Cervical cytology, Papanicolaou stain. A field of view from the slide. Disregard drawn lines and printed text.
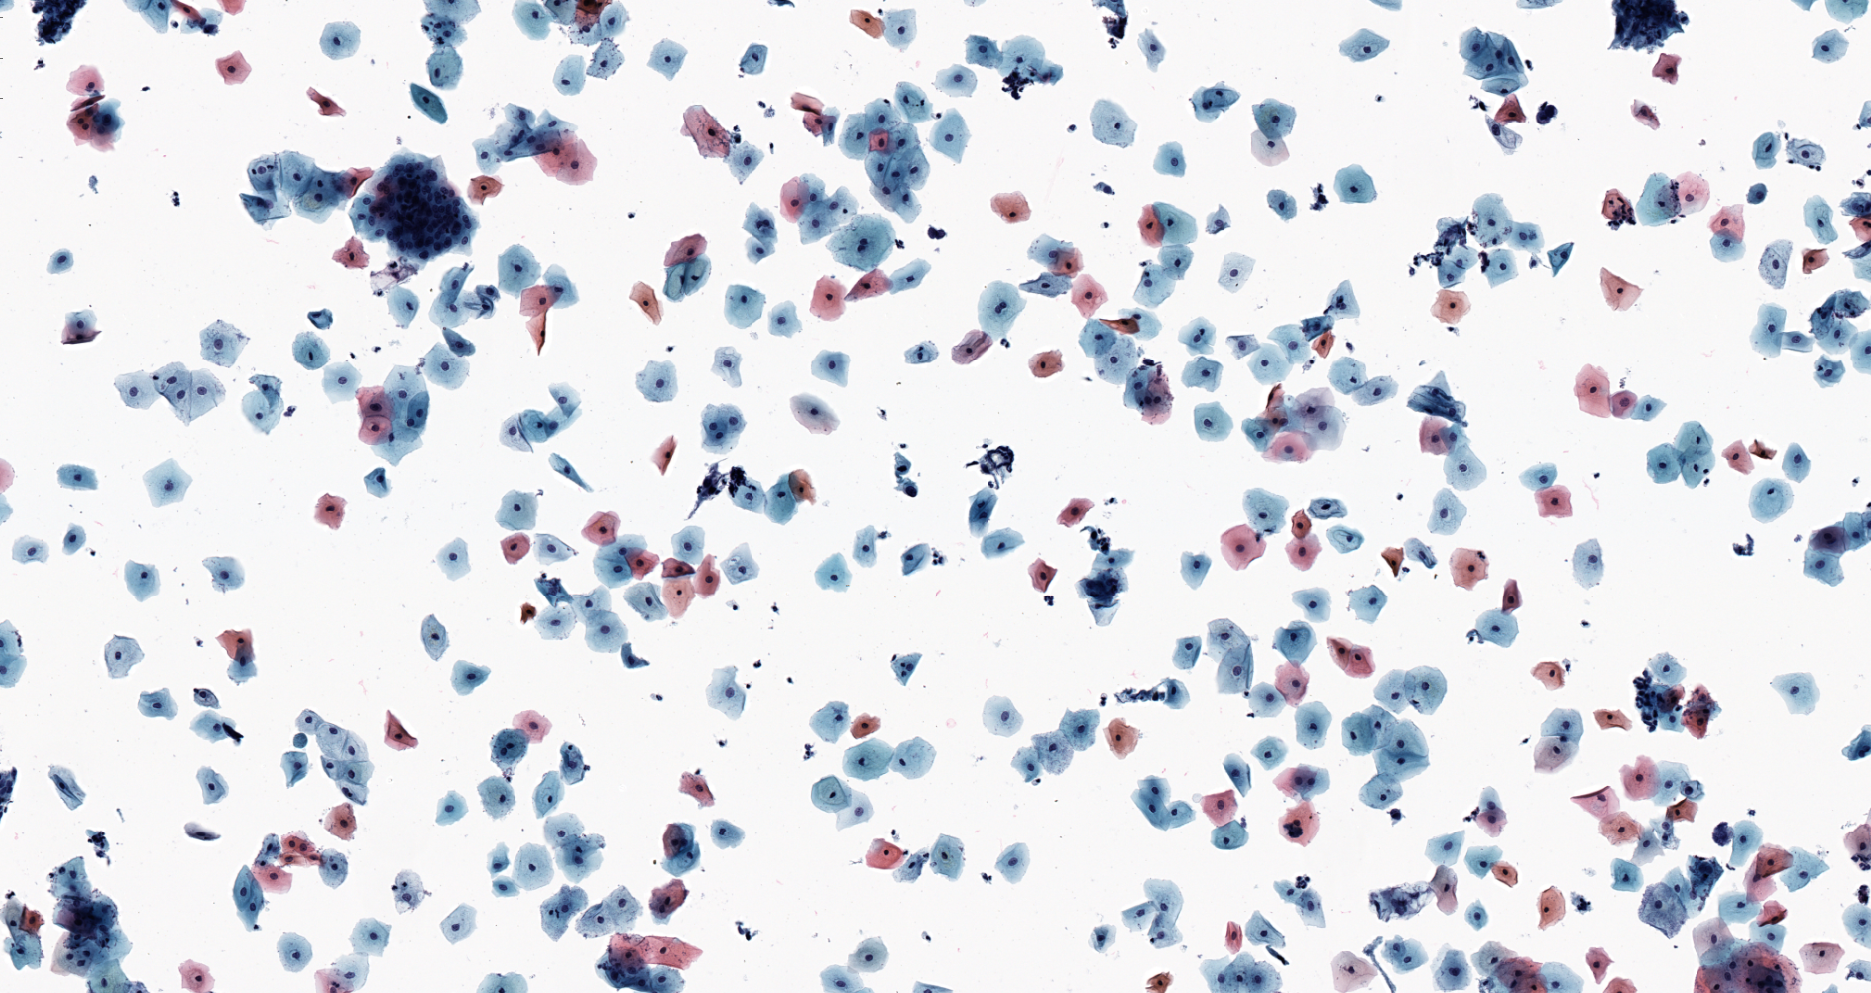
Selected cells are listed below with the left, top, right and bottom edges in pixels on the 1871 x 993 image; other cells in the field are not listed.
Squamous metaplasia at left=606, top=630, right=657, bottom=681